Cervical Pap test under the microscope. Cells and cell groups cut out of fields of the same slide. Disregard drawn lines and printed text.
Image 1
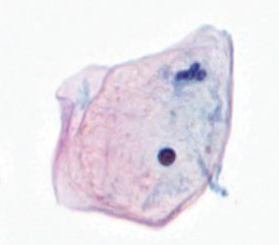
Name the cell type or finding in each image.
Superficial squamous cell(s).
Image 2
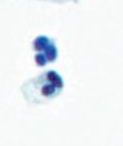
Polymorphonuclear neutrophil(s).
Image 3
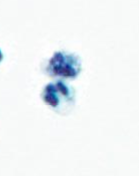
Interpretation: polymorphonuclear neutrophil(s).
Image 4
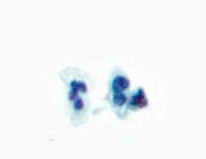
Interpretation: polymorphonuclear neutrophil(s).